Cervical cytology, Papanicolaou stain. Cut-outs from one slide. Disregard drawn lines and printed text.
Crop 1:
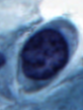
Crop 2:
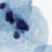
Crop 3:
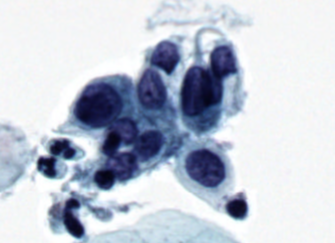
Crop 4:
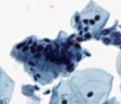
Crop 1: high-grade squamous intraepithelial lesion (HSIL)
Crop 2: ASC-H
Crop 3: high-grade squamous intraepithelial lesion (HSIL)
Crop 4: endocervical cell(s)